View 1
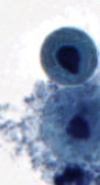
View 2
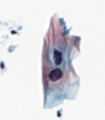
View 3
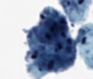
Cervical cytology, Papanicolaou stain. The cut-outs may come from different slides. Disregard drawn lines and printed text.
View 1: basal cell(s)
View 2: ASC-US
View 3: Gardnerella vaginalis (shift in flora suggestive of bacterial vaginosis)